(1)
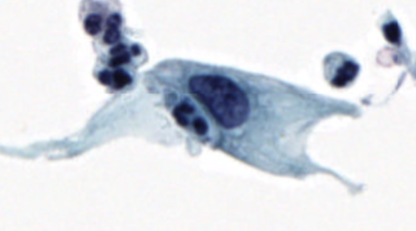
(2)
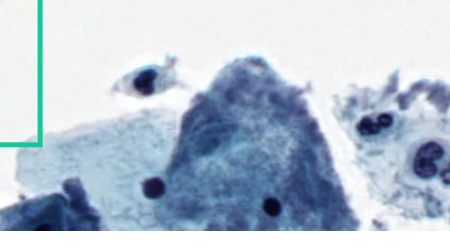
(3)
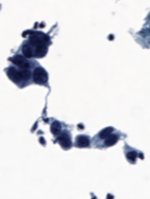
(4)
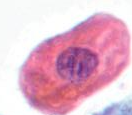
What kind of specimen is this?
Cervical cytology, Papanicolaou stain.
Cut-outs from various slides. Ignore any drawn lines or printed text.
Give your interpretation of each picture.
Image 1: atypical squamous cells of undetermined significance (ASC-US)
Image 2: superficial squamous cell(s)
Image 3: squamous cell carcinoma (SCC)
Image 4: parabasal cell(s)